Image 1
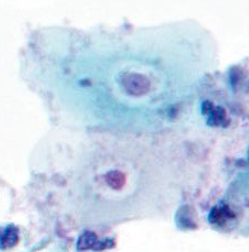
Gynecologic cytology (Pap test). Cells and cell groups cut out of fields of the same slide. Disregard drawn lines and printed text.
The finding here is Trichomonas vaginalis.
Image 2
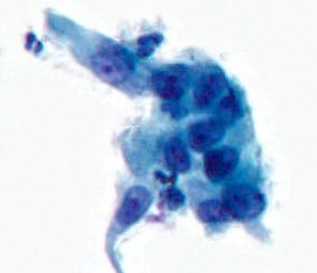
The finding here is endocervical cell(s).
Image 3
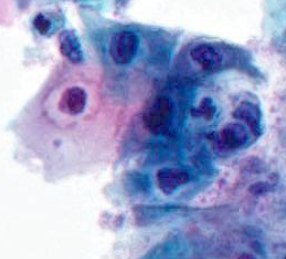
This shows ASC-US.
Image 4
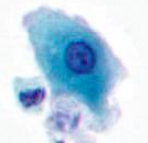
Parabasal cell(s).
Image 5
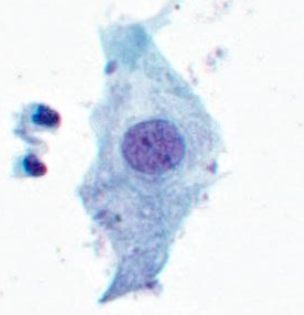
This shows squamous cell(s) with repair.